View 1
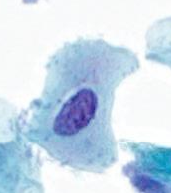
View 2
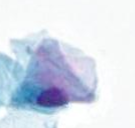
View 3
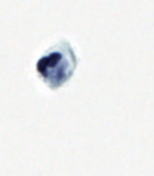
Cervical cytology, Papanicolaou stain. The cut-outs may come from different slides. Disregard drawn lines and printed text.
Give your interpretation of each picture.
View 1: squamous metaplasia
View 2: intermediate squamous cell(s)
View 3: neutrophil(s)